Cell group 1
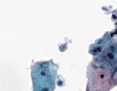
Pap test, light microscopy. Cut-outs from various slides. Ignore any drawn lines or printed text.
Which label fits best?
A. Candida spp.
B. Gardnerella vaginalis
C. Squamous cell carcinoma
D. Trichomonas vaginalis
D. Trichomonas vaginalis
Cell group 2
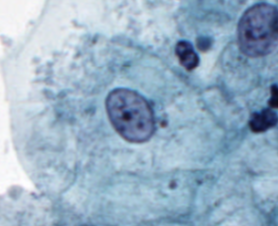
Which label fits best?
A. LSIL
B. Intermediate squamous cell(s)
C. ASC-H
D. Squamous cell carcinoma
B. Intermediate squamous cell(s)
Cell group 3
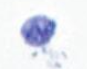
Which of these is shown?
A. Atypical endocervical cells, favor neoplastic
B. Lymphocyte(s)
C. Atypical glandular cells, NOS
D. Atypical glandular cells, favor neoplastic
B. Lymphocyte(s)